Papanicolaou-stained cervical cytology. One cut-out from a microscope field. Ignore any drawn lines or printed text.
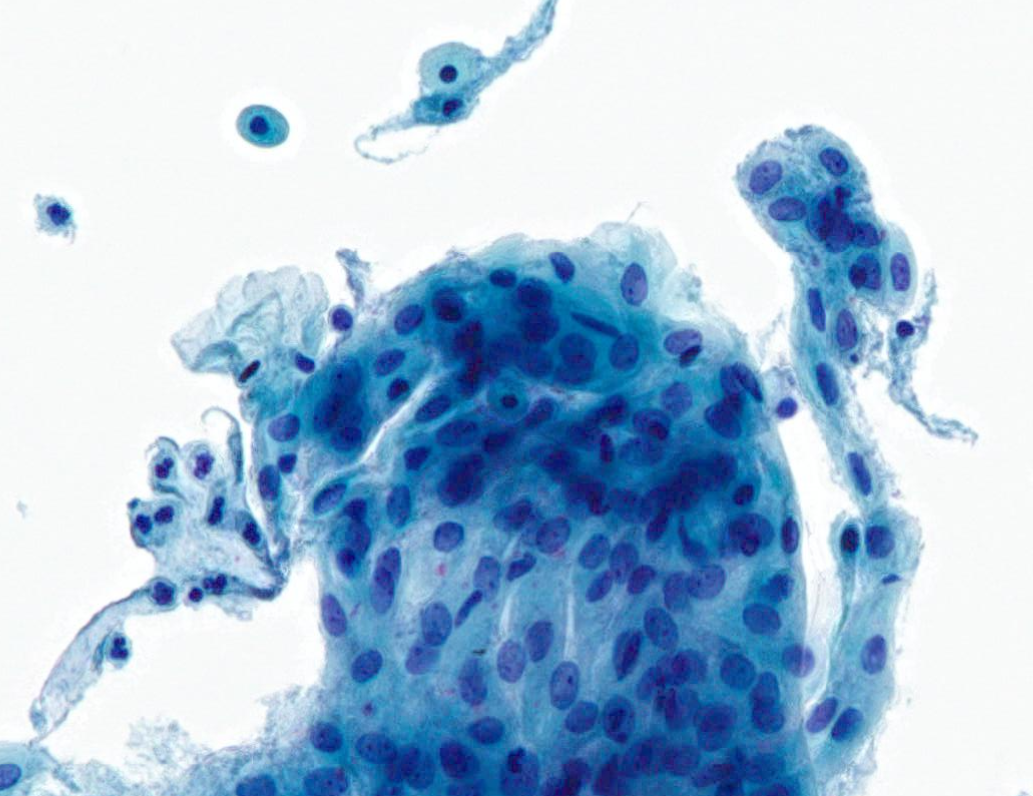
Seen here: parabasal cell(s) (category: normal cellular component).